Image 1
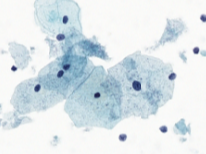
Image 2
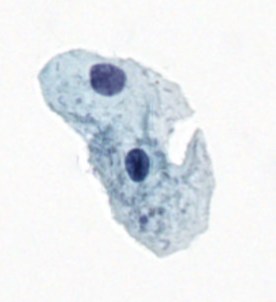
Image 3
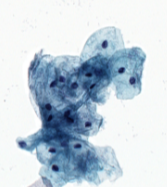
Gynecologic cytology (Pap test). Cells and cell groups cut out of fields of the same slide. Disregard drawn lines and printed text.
Image 1: Gardnerella vaginalis
Image 2: intermediate squamous cell(s)
Image 3: Gardnerella vaginalis